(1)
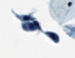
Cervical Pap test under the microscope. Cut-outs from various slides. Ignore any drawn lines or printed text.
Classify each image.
Squamous metaplasia.
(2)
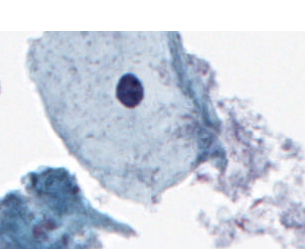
Read as intermediate squamous cell(s).